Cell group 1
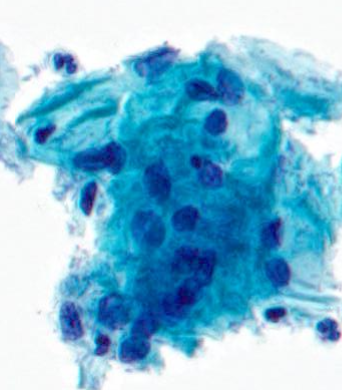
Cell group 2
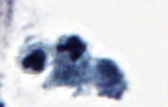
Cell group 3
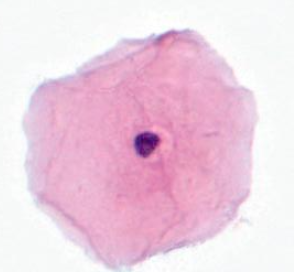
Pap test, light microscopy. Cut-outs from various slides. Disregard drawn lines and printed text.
Cell group 1: intermediate squamous cell(s)
Cell group 2: polymorphonuclear neutrophil(s)
Cell group 3: superficial squamous cell(s)